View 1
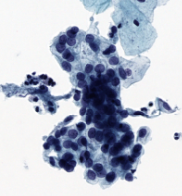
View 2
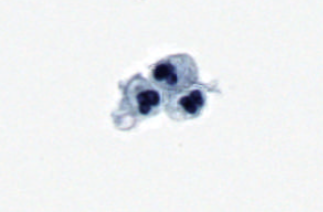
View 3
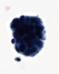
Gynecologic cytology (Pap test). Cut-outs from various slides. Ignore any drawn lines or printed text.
View 1: high-grade squamous intraepithelial lesion (HSIL)
View 2: polymorphonuclear neutrophil(s)
View 3: endometrial cells